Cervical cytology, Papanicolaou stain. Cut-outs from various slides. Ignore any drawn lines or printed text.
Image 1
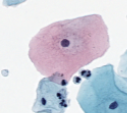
Read as superficial squamous cell(s).
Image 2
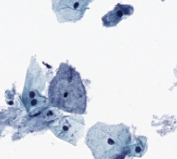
Read as Gardnerella vaginalis.